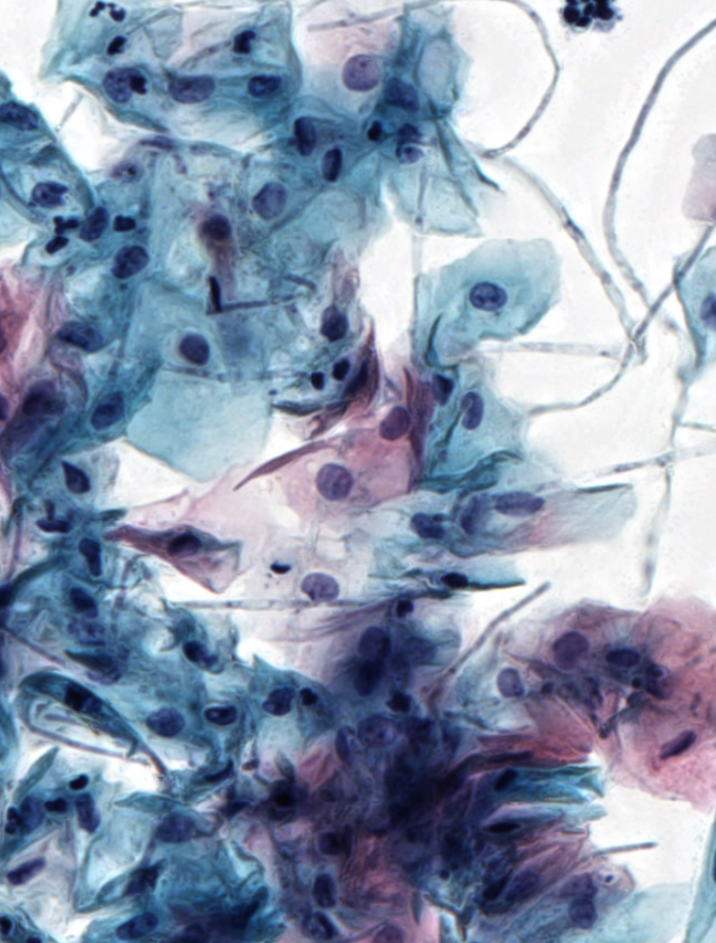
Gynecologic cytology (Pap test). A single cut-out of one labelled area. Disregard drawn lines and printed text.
Interpretation: Candida spp.